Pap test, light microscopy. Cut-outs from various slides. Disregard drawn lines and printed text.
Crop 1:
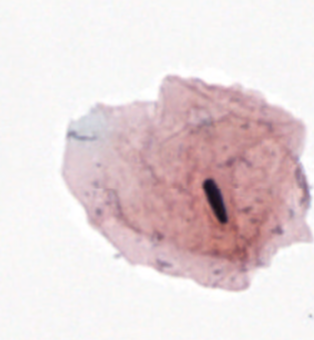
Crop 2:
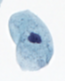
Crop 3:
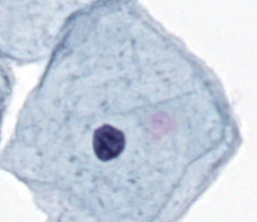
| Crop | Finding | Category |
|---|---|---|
| 1 | superficial squamous cell(s) | normal cellular component |
| 2 | atypical squamous cells of undetermined significance (ASC-US) | epithelial cell abnormality, squamous |
| 3 | intermediate squamous cell(s) | normal cellular component |